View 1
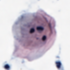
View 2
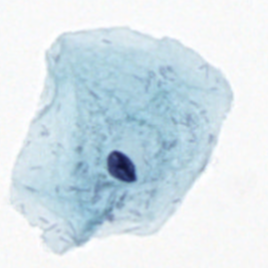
Cervical cytology, Papanicolaou stain.
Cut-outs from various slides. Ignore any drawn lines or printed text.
View 1: superficial squamous cell(s)
View 2: intermediate squamous cell(s)